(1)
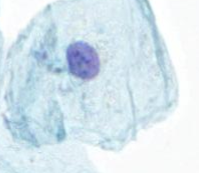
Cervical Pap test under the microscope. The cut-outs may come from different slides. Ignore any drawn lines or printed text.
Finding: intermediate squamous cell(s)
Category: normal cellular component
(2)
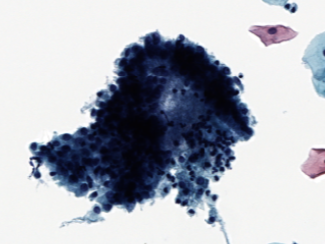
Finding: endometrial cells
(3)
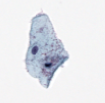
Finding: intermediate squamous cell(s)
Category: normal cellular component
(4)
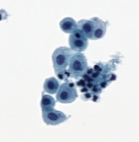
Finding: parabasal cell(s)
Category: normal cellular component
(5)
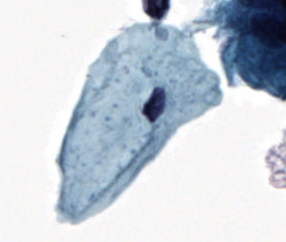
Finding: superficial squamous cell(s)
Category: normal cellular component
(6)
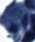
Finding: endocervical glandular cell(s)
Category: normal cellular component
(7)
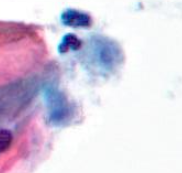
Finding: Trichomonas vaginalis
Category: organism
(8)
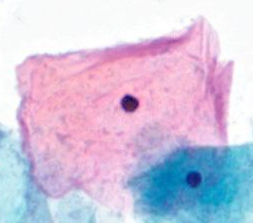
Finding: superficial squamous cell(s)
Category: normal cellular component